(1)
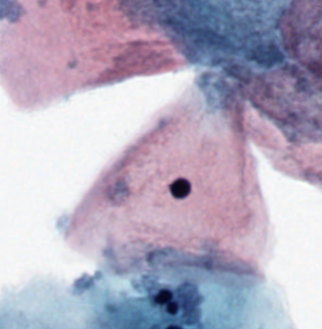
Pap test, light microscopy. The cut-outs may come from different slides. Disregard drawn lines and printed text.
Seen here: shift in flora suggestive of bacterial vaginosis (category: organism).
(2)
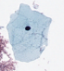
Intermediate squamous cell(s).